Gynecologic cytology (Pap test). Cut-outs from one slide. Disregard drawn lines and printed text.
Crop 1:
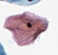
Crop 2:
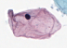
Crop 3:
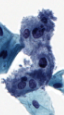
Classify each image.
Crop 1: superficial squamous cell(s)
Crop 2: superficial squamous cell(s)
Crop 3: LSIL